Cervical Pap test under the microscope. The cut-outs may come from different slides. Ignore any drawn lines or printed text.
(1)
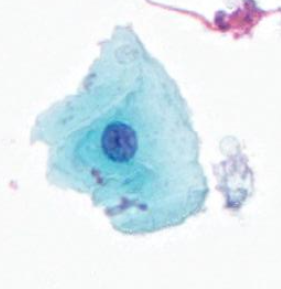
Finding: intermediate squamous cell(s)
Category: normal cellular component
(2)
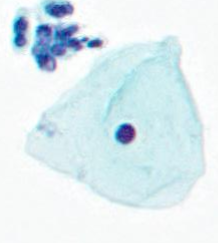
Finding: superficial squamous cell(s)
Category: normal cellular component
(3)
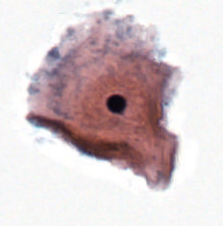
Finding: superficial squamous cell(s)
Category: normal cellular component
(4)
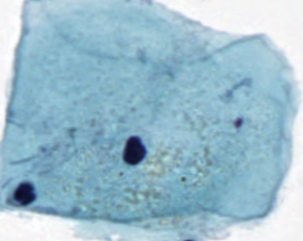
Finding: superficial squamous cell(s)
Category: normal cellular component
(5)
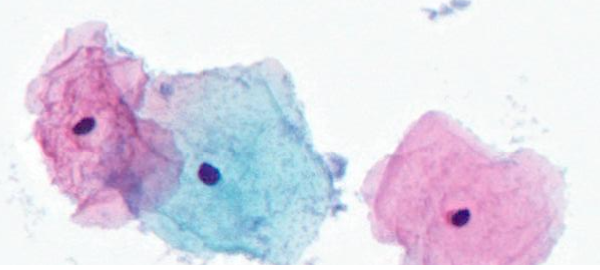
Finding: superficial squamous cell(s)
Category: normal cellular component
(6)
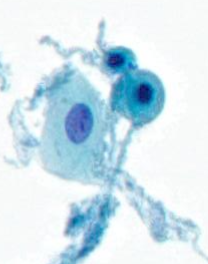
Finding: parabasal cell(s)
Category: normal cellular component
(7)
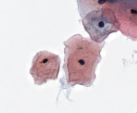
Finding: superficial squamous cell(s)
Category: normal cellular component
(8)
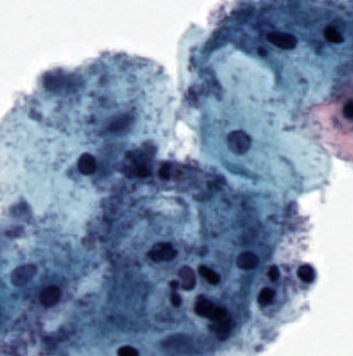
Finding: shift in flora suggestive of bacterial vaginosis
Category: organism